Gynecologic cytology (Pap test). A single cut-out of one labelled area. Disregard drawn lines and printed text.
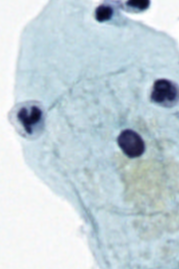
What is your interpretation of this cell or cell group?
Intermediate squamous cell(s). Category: normal cellular component.